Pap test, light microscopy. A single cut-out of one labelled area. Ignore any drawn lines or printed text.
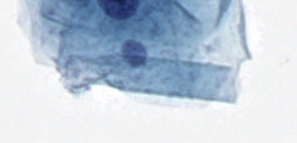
{"finding": "intermediate squamous cell(s)", "category": "normal cellular component"}